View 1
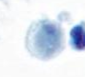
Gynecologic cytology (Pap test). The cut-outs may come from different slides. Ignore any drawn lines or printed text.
This shows Trichomonas vaginalis.
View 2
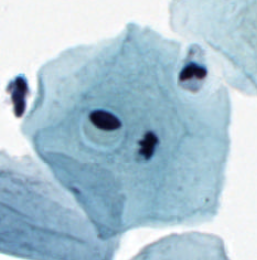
This shows superficial squamous cell(s).
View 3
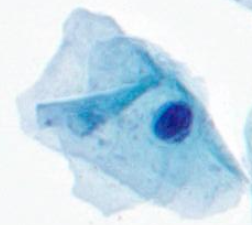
Intermediate squamous cell(s).
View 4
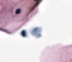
Interpretation: Trichomonas vaginalis.
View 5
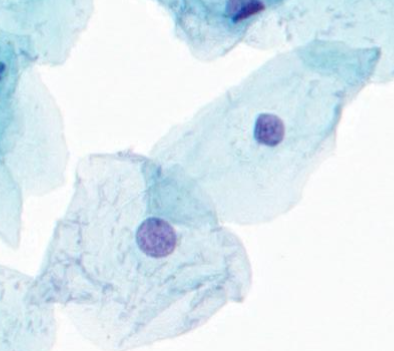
The finding here is intermediate squamous cell(s).